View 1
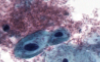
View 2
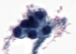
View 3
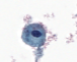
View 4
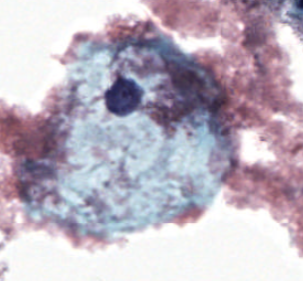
Cervical cytology, Papanicolaou stain.
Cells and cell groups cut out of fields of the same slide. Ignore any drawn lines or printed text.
View 1: parabasal cell(s)
View 2: atypical glandular cells, NOS
View 3: squamous metaplasia
View 4: intermediate squamous cell(s)